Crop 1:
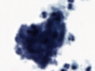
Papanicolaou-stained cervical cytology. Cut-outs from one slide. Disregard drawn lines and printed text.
Seen here: Gardnerella vaginalis (shift in flora suggestive of bacterial vaginosis) (category: organism).
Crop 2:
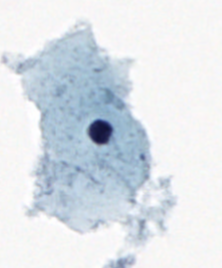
This shows intermediate squamous cell(s).
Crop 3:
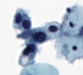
Interpretation: ASC-H.